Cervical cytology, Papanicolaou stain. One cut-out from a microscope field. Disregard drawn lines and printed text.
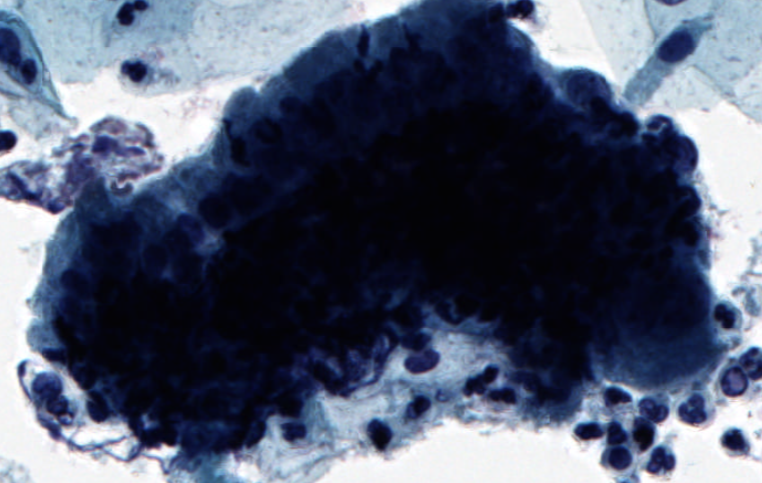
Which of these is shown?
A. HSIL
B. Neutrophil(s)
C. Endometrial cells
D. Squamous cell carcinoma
C. Endometrial cells